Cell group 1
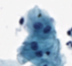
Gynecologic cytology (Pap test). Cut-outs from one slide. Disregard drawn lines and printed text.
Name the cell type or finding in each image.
Seen here: intermediate squamous cell(s) (category: normal cellular component).
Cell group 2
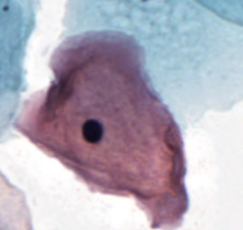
The finding here is superficial squamous cell(s).
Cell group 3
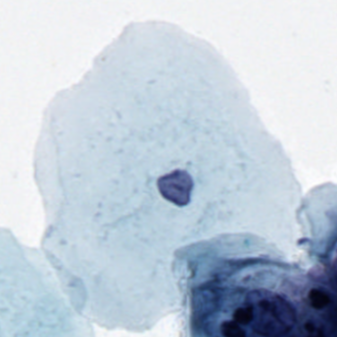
Read as intermediate squamous cell(s).